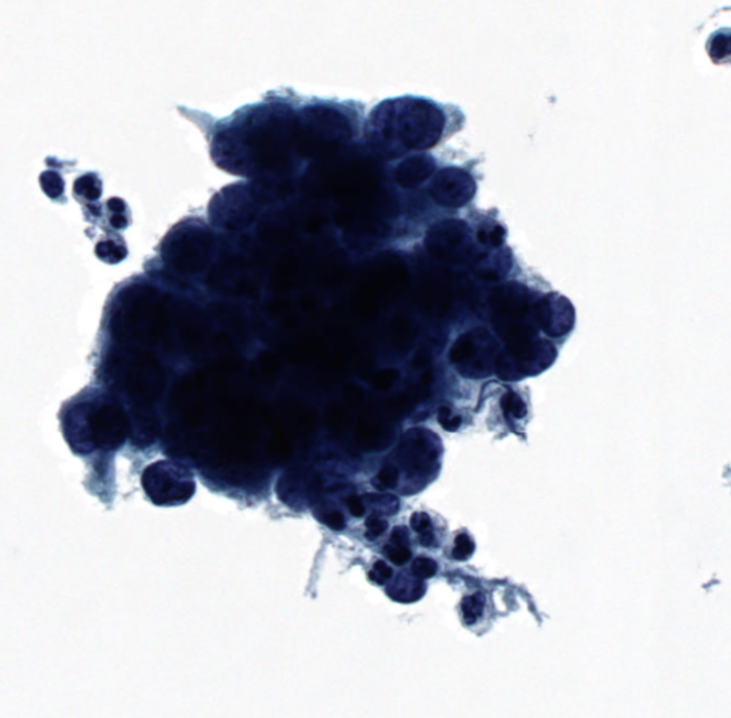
Papanicolaou-stained cervical cytology.
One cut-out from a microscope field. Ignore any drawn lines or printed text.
Finding: high-grade squamous intraepithelial lesion (HSIL)
Category: epithelial cell abnormality, squamous